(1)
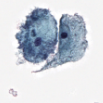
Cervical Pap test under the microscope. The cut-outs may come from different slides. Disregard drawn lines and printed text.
Read as Gardnerella vaginalis (shift in flora suggestive of bacterial vaginosis).
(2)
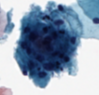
Seen here: squamous cell(s) with repair (category: non-neoplastic finding).
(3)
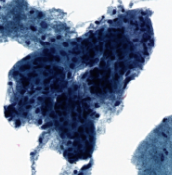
This shows parabasal cell(s).
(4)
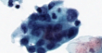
Seen here: endocervical glandular cell(s) (category: normal cellular component).
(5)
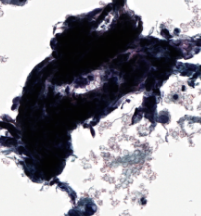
This shows high-grade squamous intraepithelial lesion (HSIL).
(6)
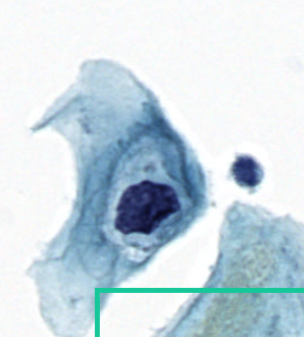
Low-grade squamous intraepithelial lesion (LSIL).
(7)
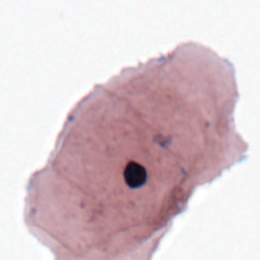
This shows superficial squamous cell(s).
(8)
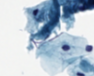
This shows fungal organisms morphologically consistent with Candida spp.